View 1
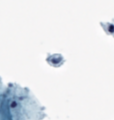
Cervical Pap test under the microscope.
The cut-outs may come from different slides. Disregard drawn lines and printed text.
Trichomonas vaginalis.
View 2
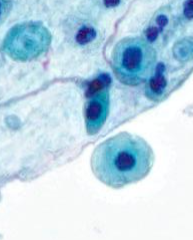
This shows parabasal cell(s).
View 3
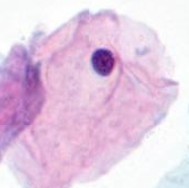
Seen here: superficial squamous cell(s) (category: normal cellular component).
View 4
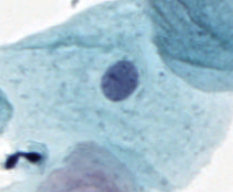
This shows intermediate squamous cell(s).